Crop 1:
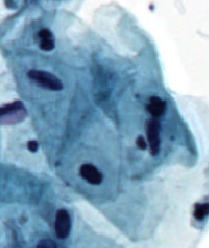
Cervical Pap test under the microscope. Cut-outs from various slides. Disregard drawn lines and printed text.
The finding here is intermediate squamous cell(s).
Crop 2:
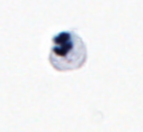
Read as neutrophil(s).
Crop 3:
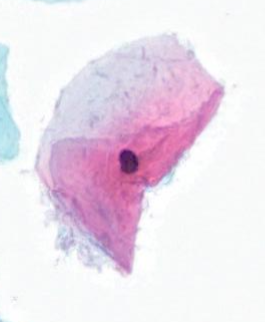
Superficial squamous cell(s). Category: normal cellular component.
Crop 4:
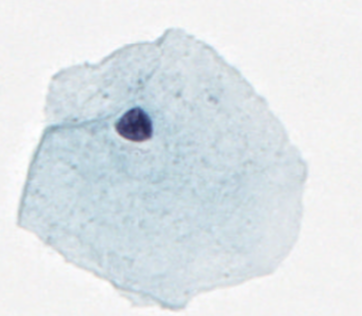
Interpretation: superficial squamous cell(s).